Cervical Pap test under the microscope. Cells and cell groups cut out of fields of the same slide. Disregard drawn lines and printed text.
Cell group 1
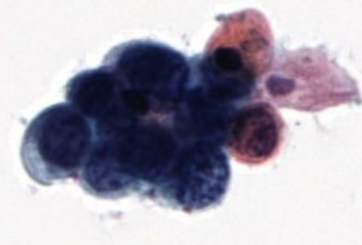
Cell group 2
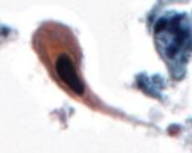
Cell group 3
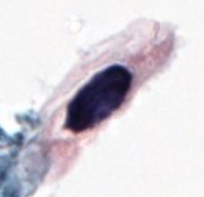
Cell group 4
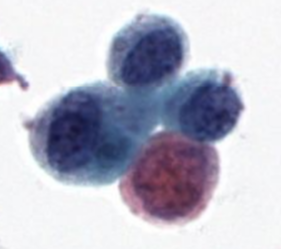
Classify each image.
Cell group 1: squamous cell carcinoma (SCC)
Cell group 2: squamous cell carcinoma (SCC)
Cell group 3: squamous cell carcinoma (SCC)
Cell group 4: HSIL